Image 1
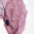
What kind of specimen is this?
Pap test, light microscopy.
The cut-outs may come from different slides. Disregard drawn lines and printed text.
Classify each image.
Superficial squamous cell(s). Category: normal cellular component.
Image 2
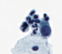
The finding here is ASC-H.
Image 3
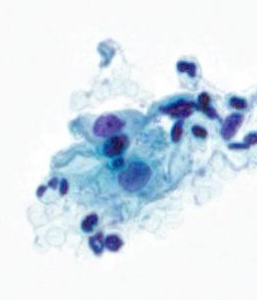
The finding here is endocervical glandular cell(s).